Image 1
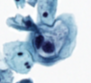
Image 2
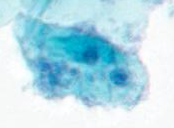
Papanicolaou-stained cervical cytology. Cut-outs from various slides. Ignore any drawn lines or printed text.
Image 1: LSIL
Image 2: Gardnerella vaginalis (shift in flora suggestive of bacterial vaginosis)